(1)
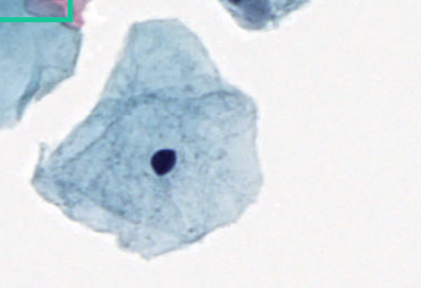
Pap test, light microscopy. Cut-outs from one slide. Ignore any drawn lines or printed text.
This shows superficial squamous cell(s).
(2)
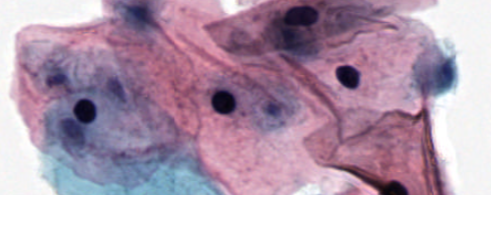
The finding here is superficial squamous cell(s).
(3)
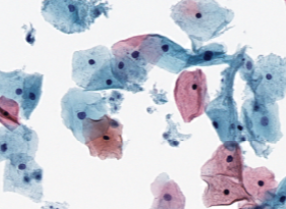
Interpretation: Gardnerella vaginalis (shift in flora suggestive of bacterial vaginosis).
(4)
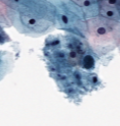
Seen here: Gardnerella vaginalis (shift in flora suggestive of bacterial vaginosis) (category: organism).
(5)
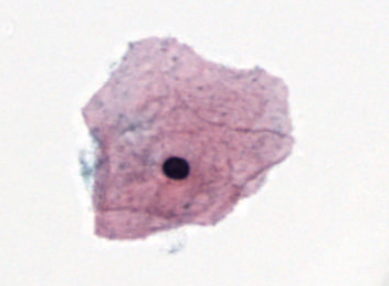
This shows superficial squamous cell(s).